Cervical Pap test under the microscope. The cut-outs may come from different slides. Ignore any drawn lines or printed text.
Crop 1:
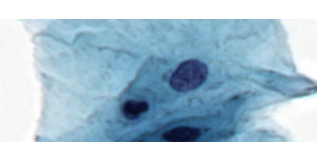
Finding: intermediate squamous cell(s)
Category: normal cellular component
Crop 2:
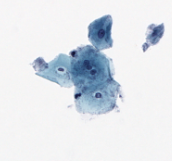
Finding: squamous cell(s) with a perinuclear halo
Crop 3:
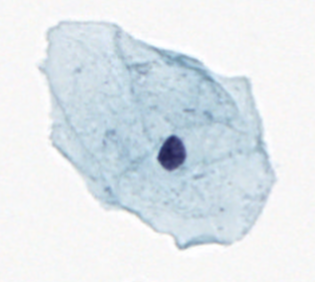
Finding: intermediate squamous cell(s)
Category: normal cellular component
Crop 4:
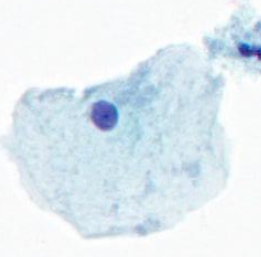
Finding: intermediate squamous cell(s)
Category: normal cellular component